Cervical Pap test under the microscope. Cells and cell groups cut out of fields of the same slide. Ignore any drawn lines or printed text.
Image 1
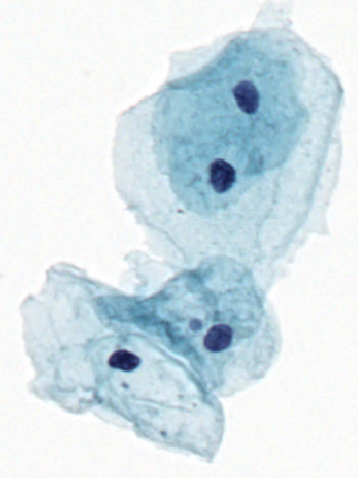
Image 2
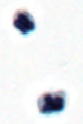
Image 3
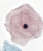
Image 1: intermediate squamous cell(s)
Image 2: polymorphonuclear neutrophil(s)
Image 3: superficial squamous cell(s)